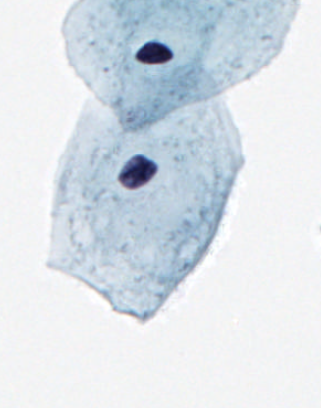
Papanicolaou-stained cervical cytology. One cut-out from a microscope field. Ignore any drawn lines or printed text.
Finding: intermediate squamous cell(s)
Category: normal cellular component